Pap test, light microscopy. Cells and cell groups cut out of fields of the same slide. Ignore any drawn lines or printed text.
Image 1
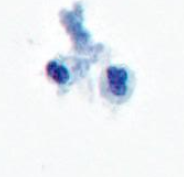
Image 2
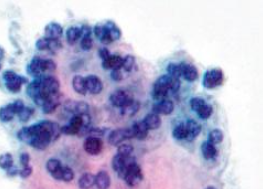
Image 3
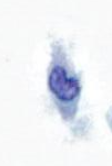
Image 1: polymorphonuclear neutrophil(s)
Image 2: polymorphonuclear neutrophil(s)
Image 3: histiocyte(s)